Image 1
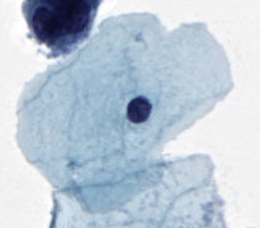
Gynecologic cytology (Pap test).
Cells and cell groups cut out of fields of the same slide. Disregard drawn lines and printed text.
The finding here is superficial squamous cell(s).
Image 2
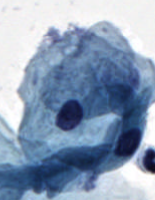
The finding here is intermediate squamous cell(s).
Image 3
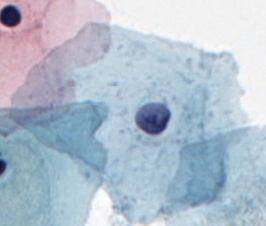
Interpretation: intermediate squamous cell(s).
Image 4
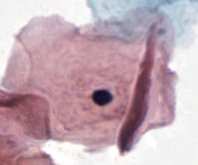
Interpretation: superficial squamous cell(s).
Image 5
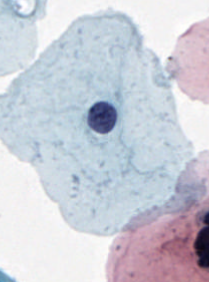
Intermediate squamous cell(s).